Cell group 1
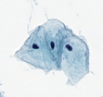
Cervical Pap test under the microscope.
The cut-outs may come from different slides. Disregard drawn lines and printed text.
The finding here is superficial squamous cell(s).
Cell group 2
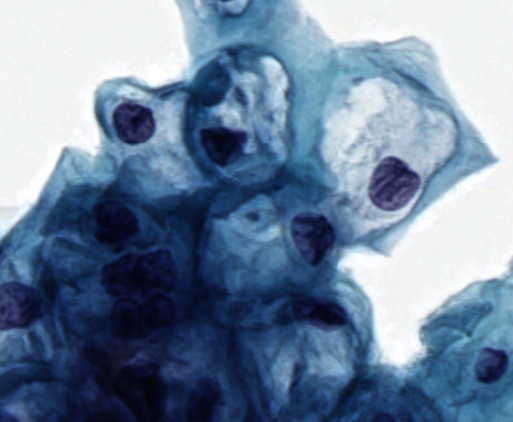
Interpretation: LSIL.
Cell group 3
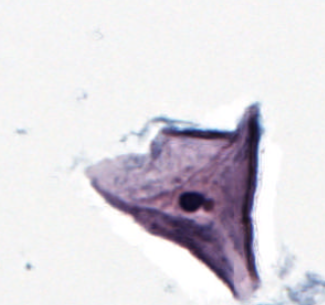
This shows superficial squamous cell(s).